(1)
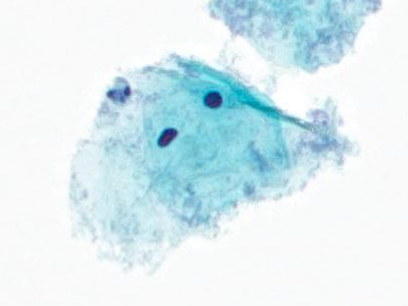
Papanicolaou-stained cervical cytology.
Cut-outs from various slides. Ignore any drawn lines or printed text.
Superficial squamous cell(s). Category: normal cellular component.
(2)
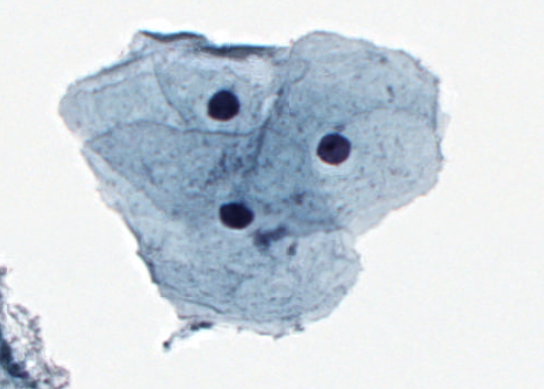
Seen here: intermediate squamous cell(s) (category: normal cellular component).
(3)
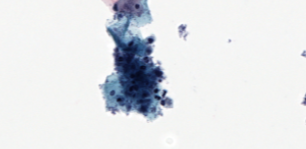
Seen here: shift in flora suggestive of bacterial vaginosis (category: organism).
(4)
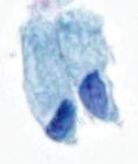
Endocervical glandular cell(s).
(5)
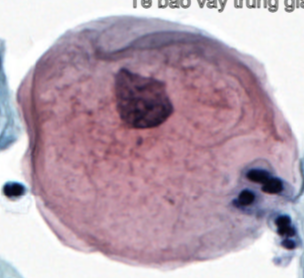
LSIL.
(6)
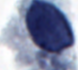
This shows HSIL.